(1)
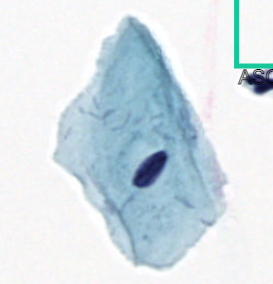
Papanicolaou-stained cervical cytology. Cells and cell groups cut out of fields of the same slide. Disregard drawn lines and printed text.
Interpretation: intermediate squamous cell(s).
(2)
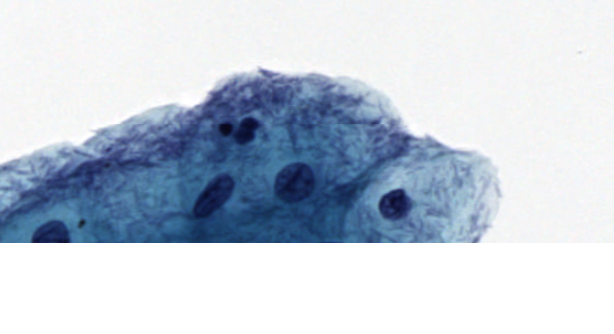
Intermediate squamous cell(s).
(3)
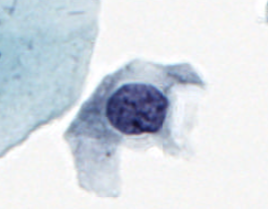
Interpretation: ASC-US.
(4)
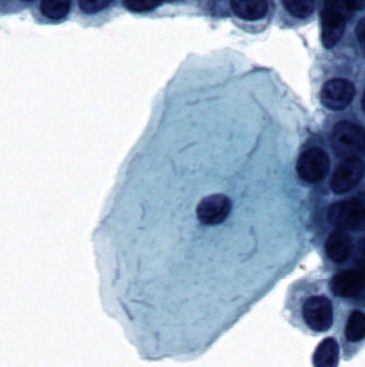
Intermediate squamous cell(s).
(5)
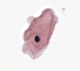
Read as superficial squamous cell(s).
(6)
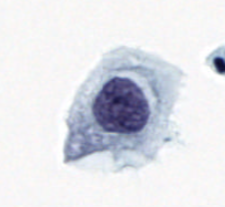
Seen here: ASC-US (category: epithelial cell abnormality, squamous).